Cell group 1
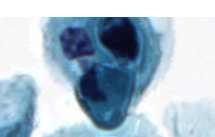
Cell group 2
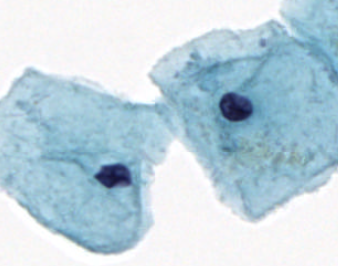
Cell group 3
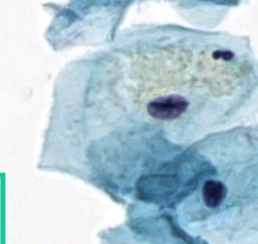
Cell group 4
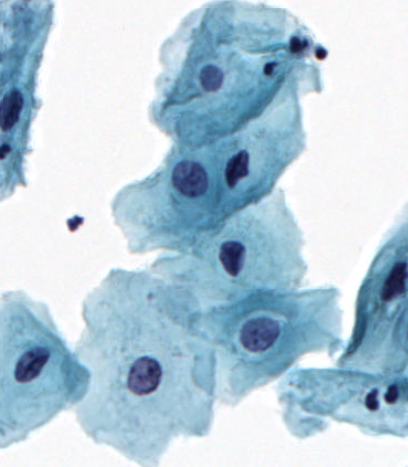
Cervical Pap test under the microscope.
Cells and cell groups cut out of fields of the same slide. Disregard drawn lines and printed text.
Cell group 1: atypical squamous cells, cannot exclude HSIL (ASC-H)
Cell group 2: intermediate squamous cell(s)
Cell group 3: intermediate squamous cell(s)
Cell group 4: intermediate squamous cell(s)